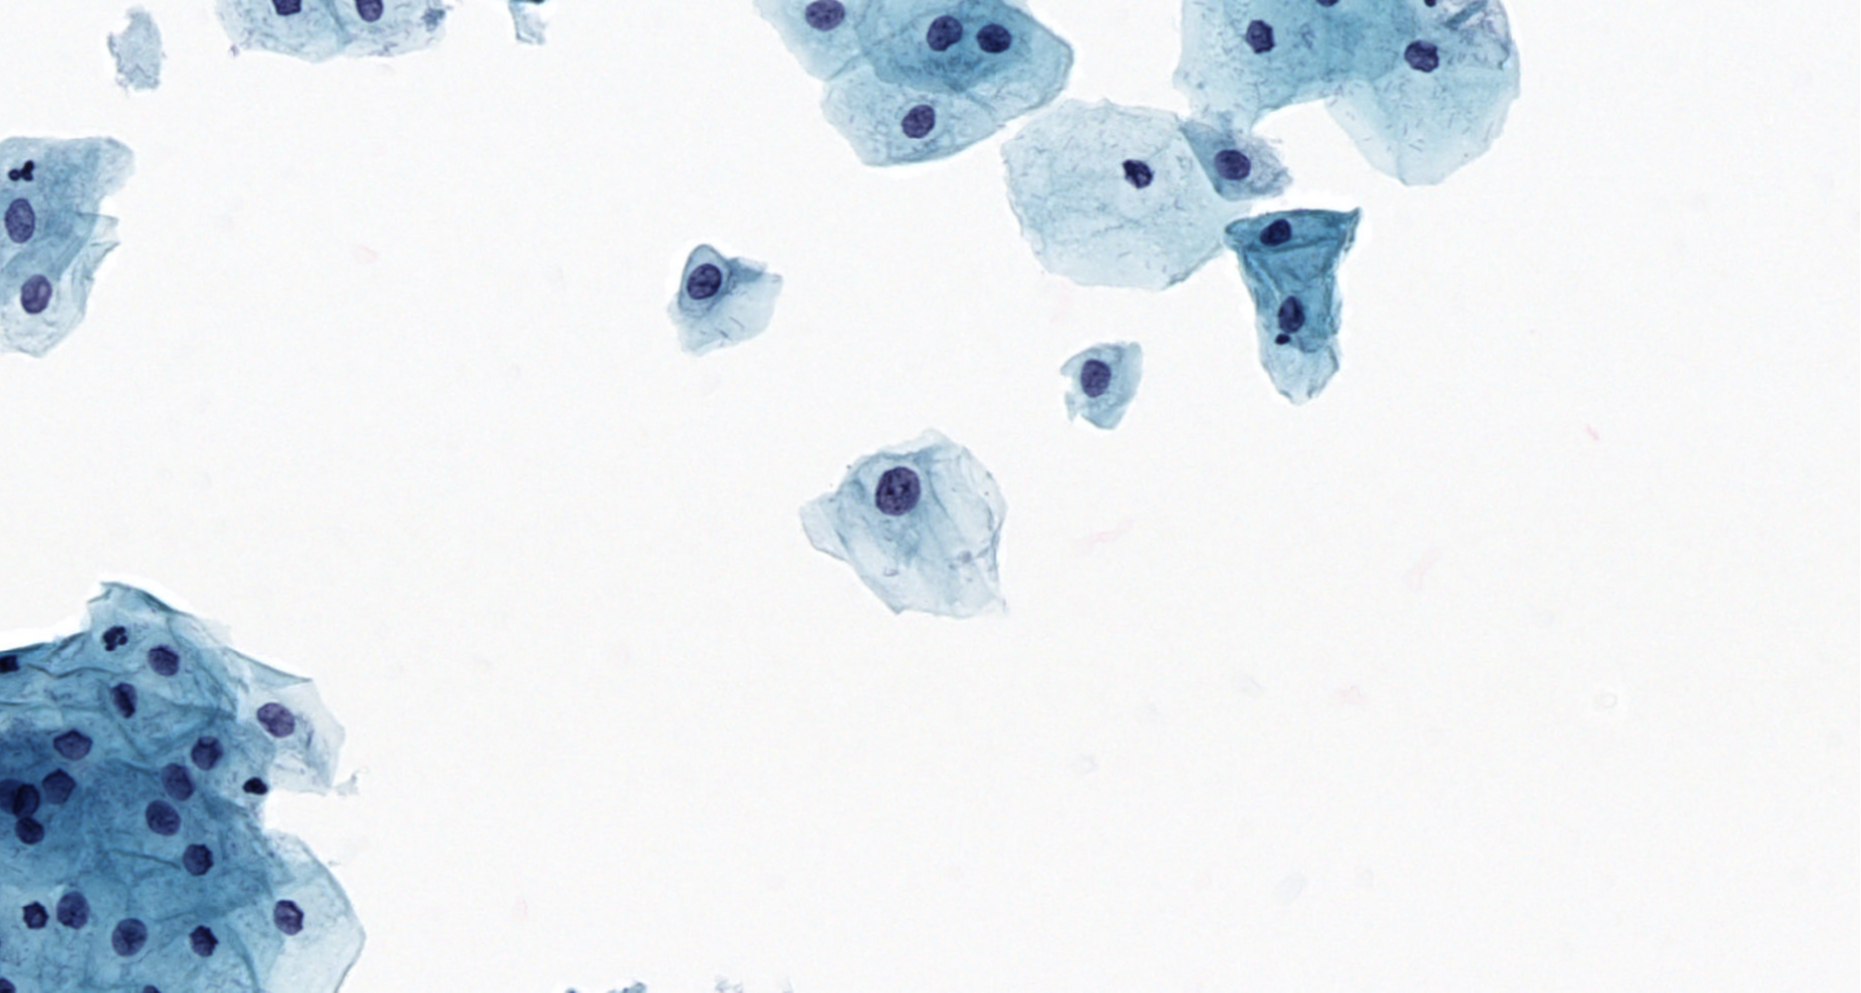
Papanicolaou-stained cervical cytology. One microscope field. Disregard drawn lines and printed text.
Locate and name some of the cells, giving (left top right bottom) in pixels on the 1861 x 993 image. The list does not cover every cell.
Intermediate squamous cell(s) at (0 128 149 349)
Intermediate squamous cell(s) at (7 563 398 993)
Atypical squamous cells of undetermined significance (ASC-US) at (643 191 809 390)
Intermediate squamous cell(s) at (767 6 1076 207)
Intermediate squamous cell(s) at (781 395 1032 662)
Atypical squamous cells of undetermined significance (ASC-US) at (1052 316 1148 454)
Intermediate squamous cell(s) at (1179 0 1537 406)